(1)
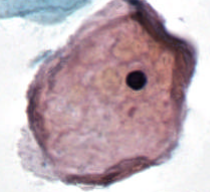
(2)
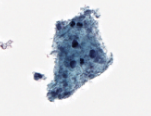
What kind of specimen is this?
Cervical Pap test under the microscope.
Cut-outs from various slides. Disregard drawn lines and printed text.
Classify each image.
Image 1: superficial squamous cell(s)
Image 2: Gardnerella vaginalis